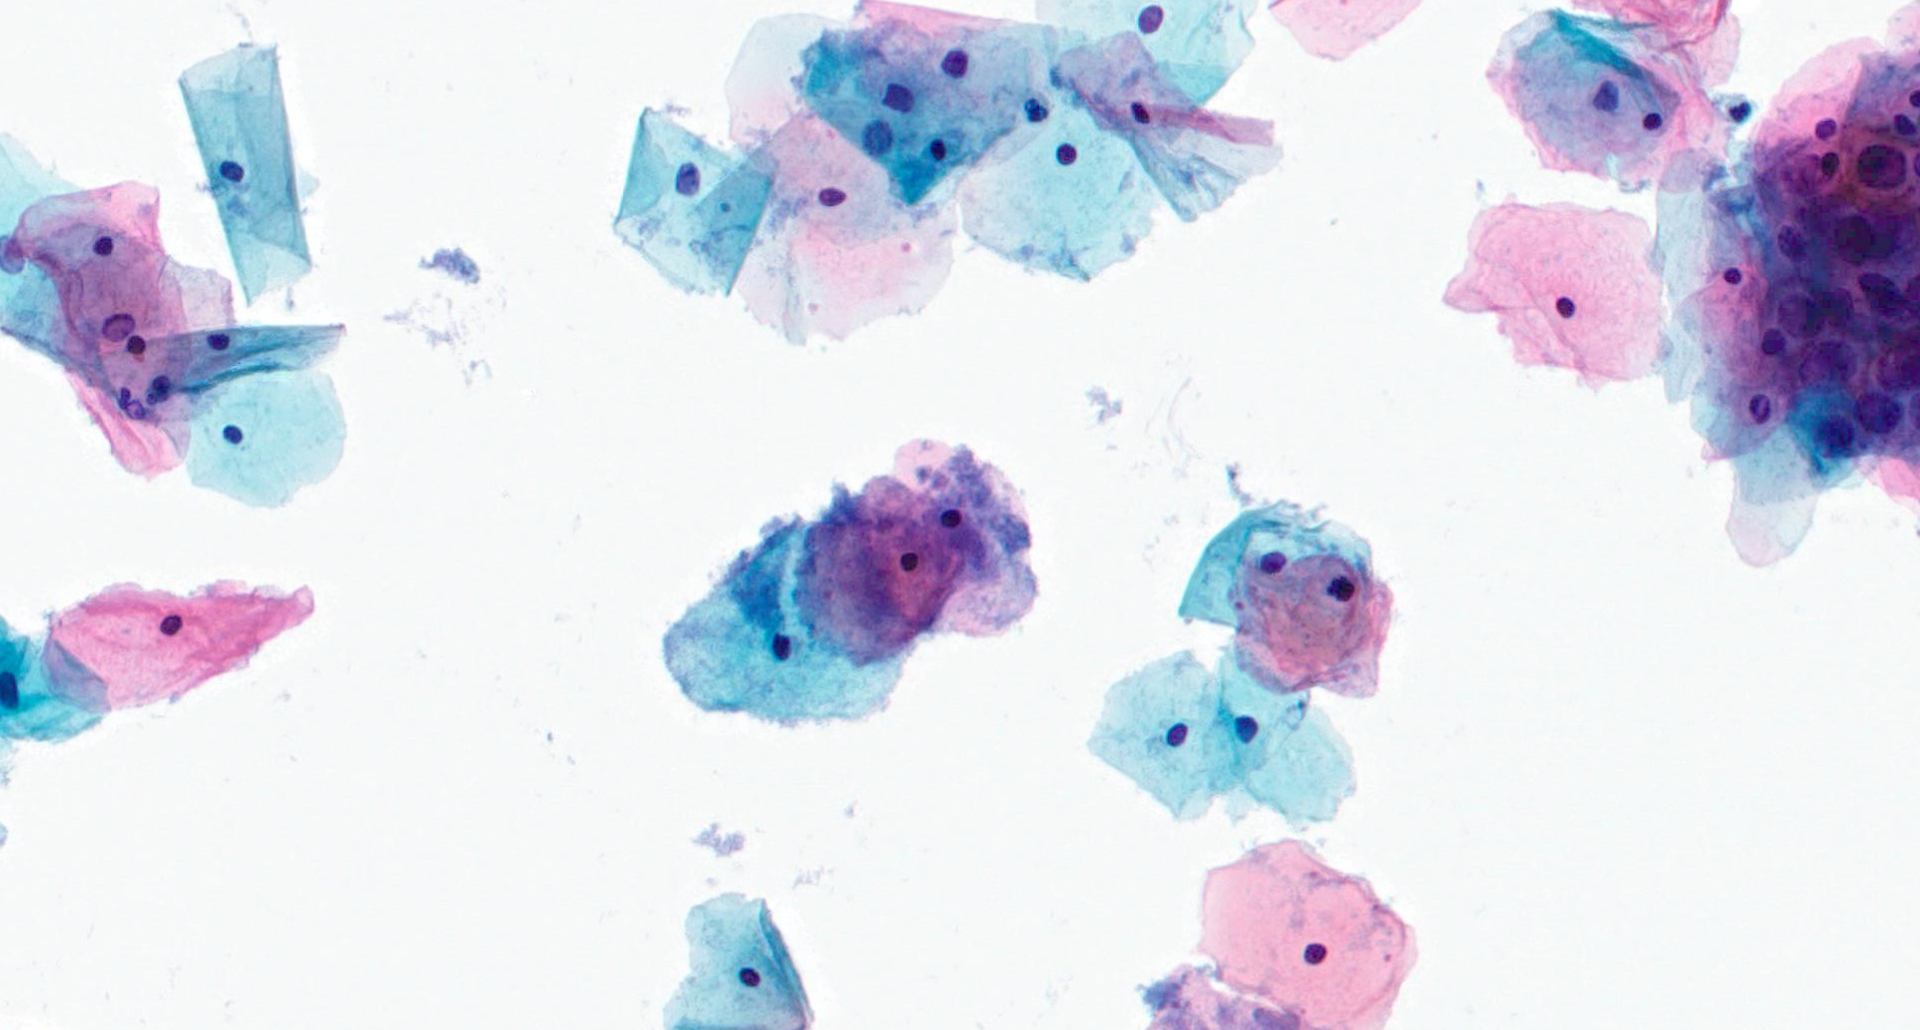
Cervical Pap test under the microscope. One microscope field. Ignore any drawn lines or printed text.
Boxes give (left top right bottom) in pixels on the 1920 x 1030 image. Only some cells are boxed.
- (0 543 350 760): superficial squamous cell(s)
- (7 153 250 494): superficial squamous cell(s)
- (566 85 801 331): intermediate squamous cell(s)
- (600 424 1058 760): Gardnerella vaginalis (shift in flora suggestive of bacterial vaginosis)
- (720 0 993 281): intermediate squamous cell(s)
- (1069 469 1428 852): superficial squamous cell(s)
- (1437 171 1705 408): superficial squamous cell(s)